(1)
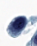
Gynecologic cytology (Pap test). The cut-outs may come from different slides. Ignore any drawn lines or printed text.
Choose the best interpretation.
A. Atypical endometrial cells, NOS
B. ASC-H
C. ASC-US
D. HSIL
B. ASC-H
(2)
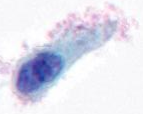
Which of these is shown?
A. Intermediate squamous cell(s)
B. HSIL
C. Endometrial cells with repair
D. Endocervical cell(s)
B. HSIL
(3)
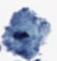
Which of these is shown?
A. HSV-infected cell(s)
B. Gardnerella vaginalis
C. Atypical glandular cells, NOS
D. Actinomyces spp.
B. Gardnerella vaginalis